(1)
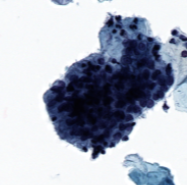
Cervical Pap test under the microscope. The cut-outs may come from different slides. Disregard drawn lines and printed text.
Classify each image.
Interpretation: atypical squamous cells of undetermined significance (ASC-US).
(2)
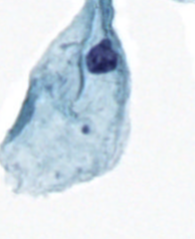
Intermediate squamous cell(s).
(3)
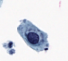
Read as low-grade squamous intraepithelial lesion (LSIL).
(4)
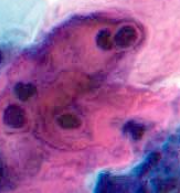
Read as keratotic change.
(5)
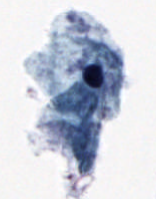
Interpretation: intermediate squamous cell(s).